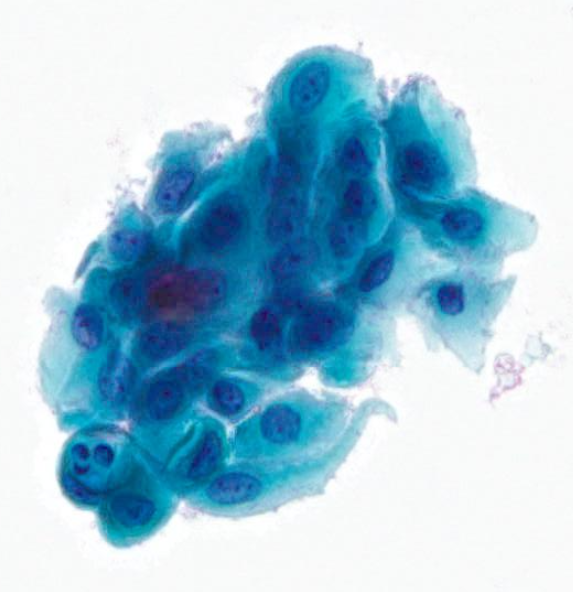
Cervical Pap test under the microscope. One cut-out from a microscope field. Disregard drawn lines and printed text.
Squamous metaplasia.